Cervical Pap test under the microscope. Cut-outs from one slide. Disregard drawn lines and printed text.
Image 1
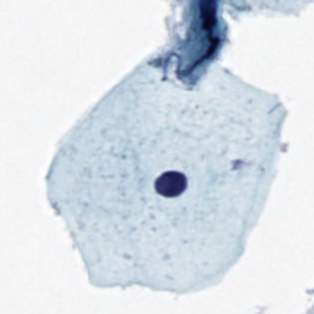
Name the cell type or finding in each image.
Read as superficial squamous cell(s).
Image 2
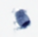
Seen here: endocervical glandular cell(s) (category: normal cellular component).
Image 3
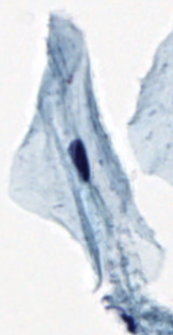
Superficial squamous cell(s).
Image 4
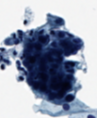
Parabasal cell(s).
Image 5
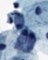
The finding here is endocervical glandular cell(s).
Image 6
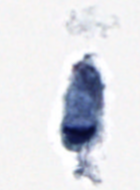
Endocervical glandular cell(s).